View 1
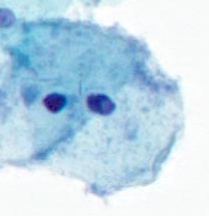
Cervical Pap test under the microscope.
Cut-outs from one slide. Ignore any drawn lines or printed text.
Interpretation: Gardnerella vaginalis (shift in flora suggestive of bacterial vaginosis).
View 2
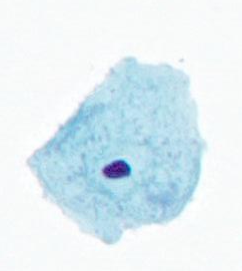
Read as intermediate squamous cell(s).
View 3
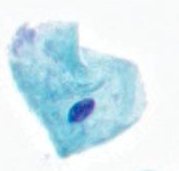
The finding here is intermediate squamous cell(s).
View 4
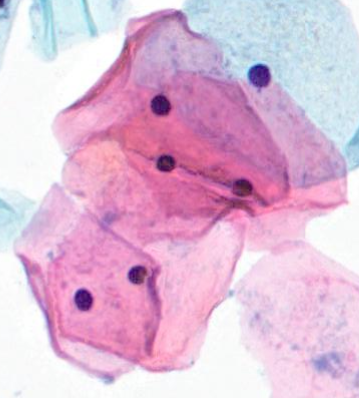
Interpretation: superficial squamous cell(s).
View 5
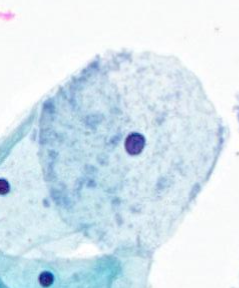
Gardnerella vaginalis (shift in flora suggestive of bacterial vaginosis). Category: organism.